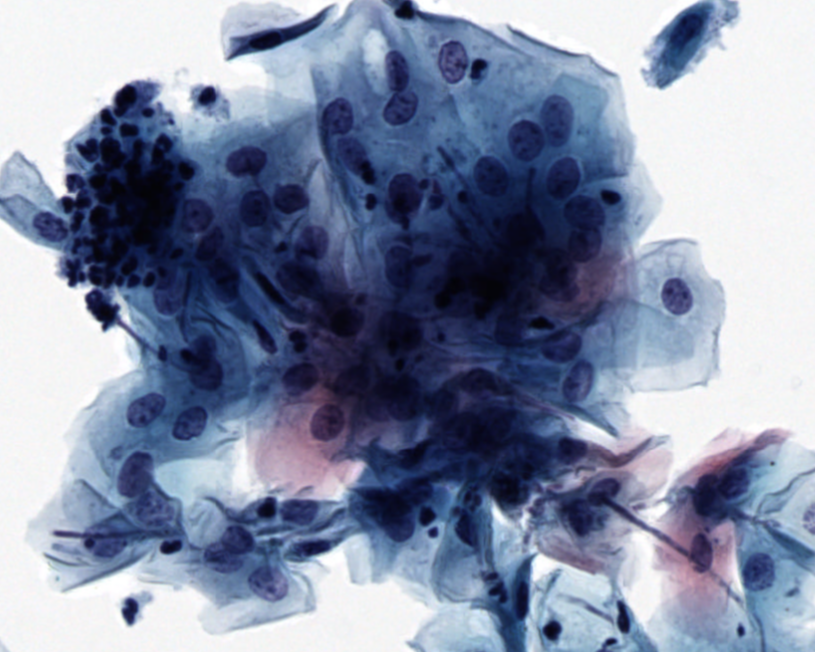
Pap test, light microscopy.
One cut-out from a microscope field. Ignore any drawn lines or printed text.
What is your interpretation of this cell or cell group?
The finding here is Candida spp.